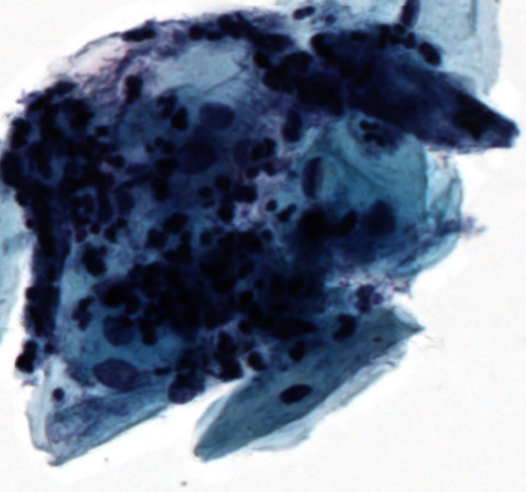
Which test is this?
Pap test, light microscopy.
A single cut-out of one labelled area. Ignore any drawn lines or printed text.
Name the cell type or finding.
Polymorphonuclear neutrophil(s).